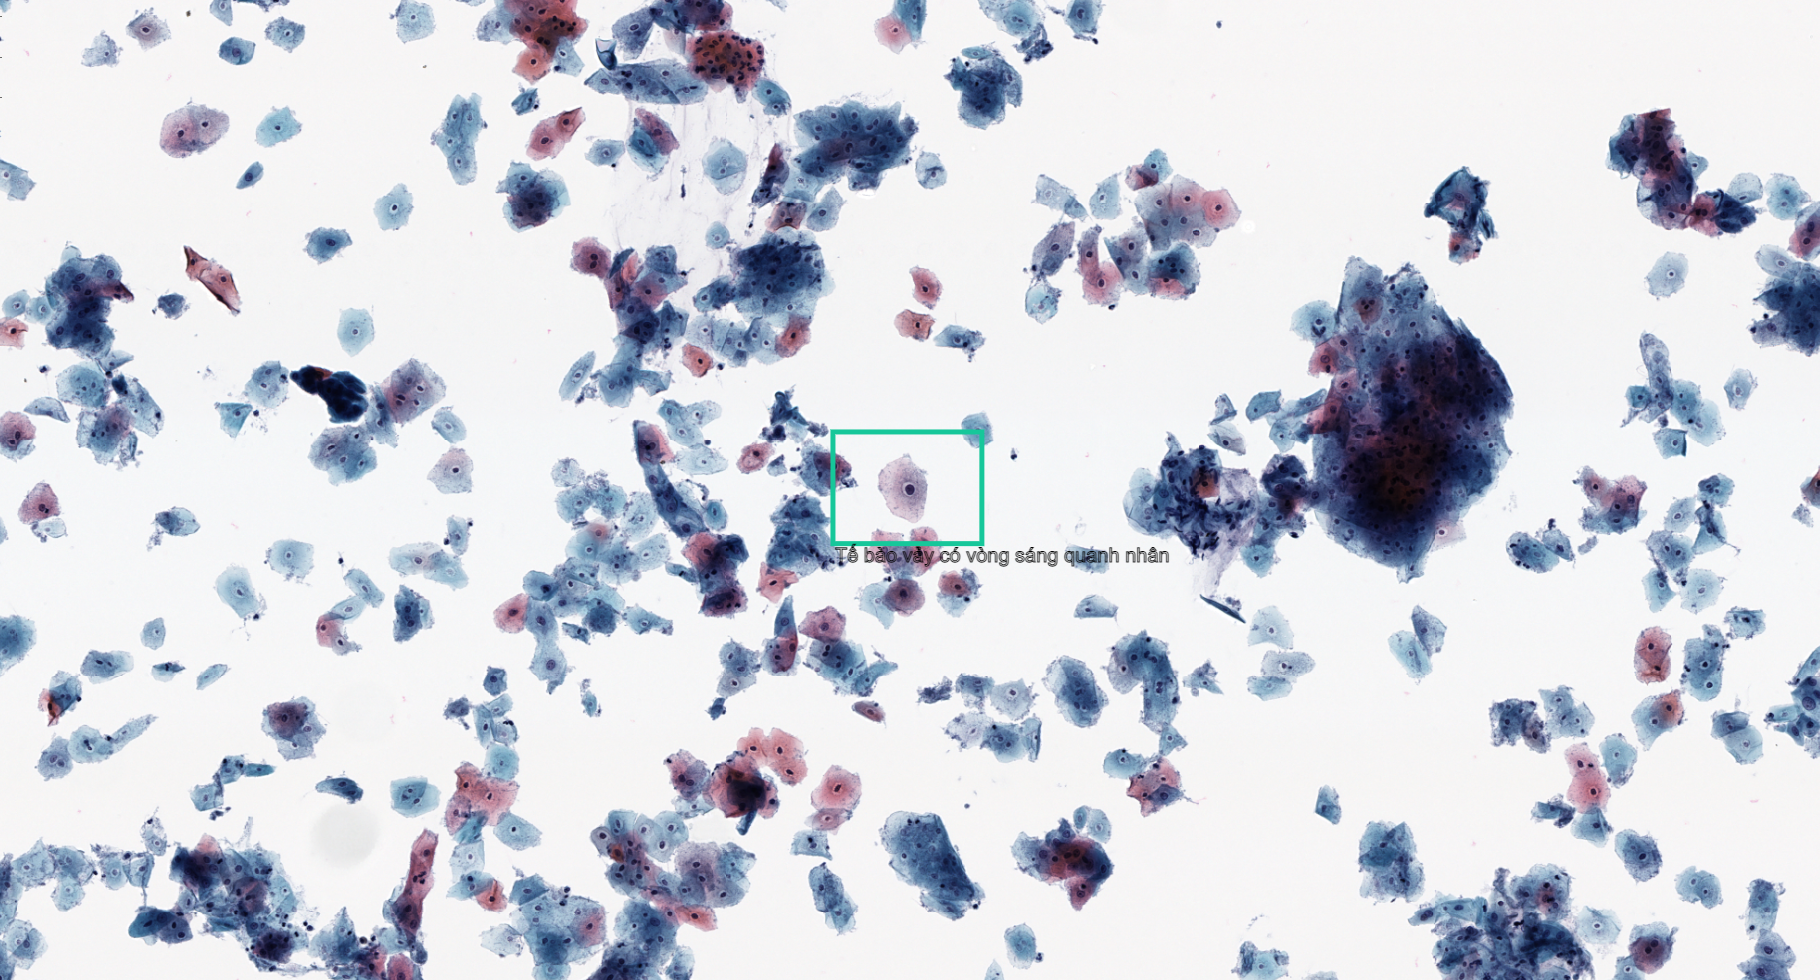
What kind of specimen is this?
Gynecologic cytology (Pap test).
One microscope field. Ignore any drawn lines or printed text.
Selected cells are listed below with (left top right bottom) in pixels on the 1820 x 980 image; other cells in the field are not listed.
1. Squamous cell(s) with a perinuclear halo: (222 499 356 608)
2. Squamous cell(s) with a perinuclear halo: (322 149 475 263)
3. Squamous cell(s) with a perinuclear halo: (833 432 982 544)
4. Squamous cell(s) with a perinuclear halo: (1180 570 1394 761)